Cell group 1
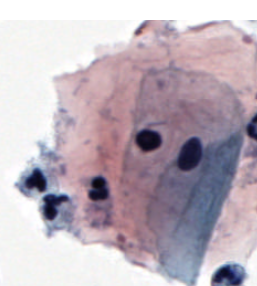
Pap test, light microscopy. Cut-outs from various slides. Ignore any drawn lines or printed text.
This shows superficial squamous cell(s).
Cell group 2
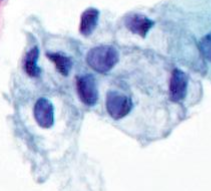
Read as endocervical cell(s).